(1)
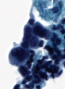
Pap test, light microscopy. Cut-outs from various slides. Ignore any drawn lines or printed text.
Read as HSIL.
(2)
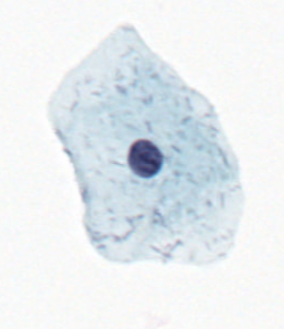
Intermediate squamous cell(s). Category: normal cellular component.